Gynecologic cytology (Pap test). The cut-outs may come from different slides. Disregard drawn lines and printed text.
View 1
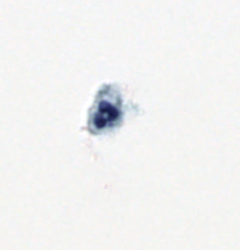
Neutrophil(s).
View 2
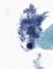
Shift in flora suggestive of bacterial vaginosis.
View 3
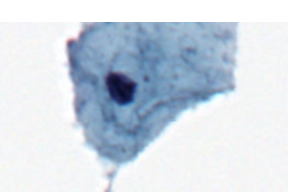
Interpretation: intermediate squamous cell(s).
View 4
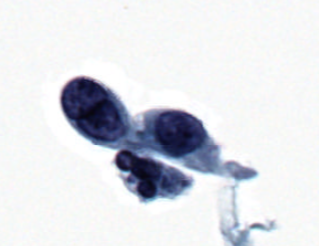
Read as adenocarcinoma, NOS.
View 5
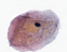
Read as superficial squamous cell(s).
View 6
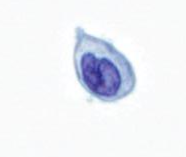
This shows HSIL.